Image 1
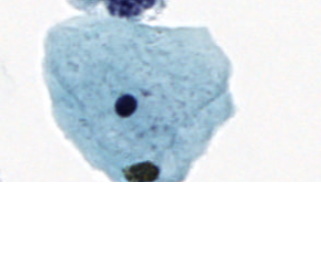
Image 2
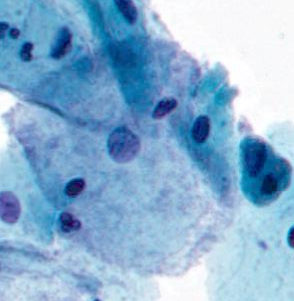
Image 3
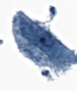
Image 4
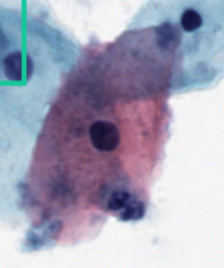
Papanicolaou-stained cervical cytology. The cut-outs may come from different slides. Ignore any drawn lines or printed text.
Image 1: superficial squamous cell(s)
Image 2: Gardnerella vaginalis
Image 3: Gardnerella vaginalis
Image 4: Gardnerella vaginalis